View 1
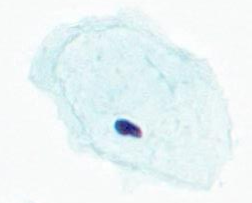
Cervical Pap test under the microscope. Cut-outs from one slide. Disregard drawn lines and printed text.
{"finding": "superficial squamous cell(s)", "category": "normal cellular component"}
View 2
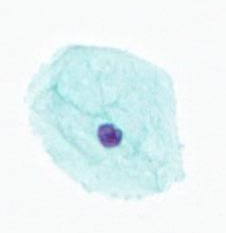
{"finding": "superficial squamous cell(s)", "category": "normal cellular component"}
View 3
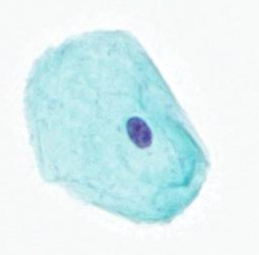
{"finding": "intermediate squamous cell(s)", "category": "normal cellular component"}
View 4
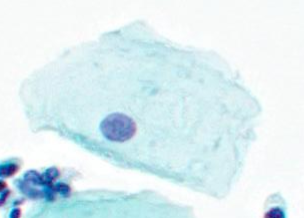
{"finding": "intermediate squamous cell(s)", "category": "normal cellular component"}
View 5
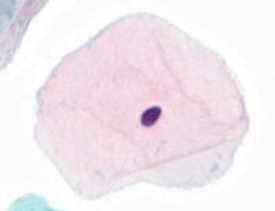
{"finding": "superficial squamous cell(s)", "category": "normal cellular component"}
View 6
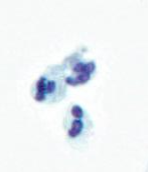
{"finding": "neutrophil(s)"}
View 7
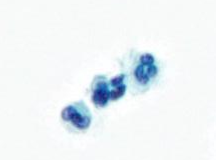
{"finding": "neutrophil(s)"}
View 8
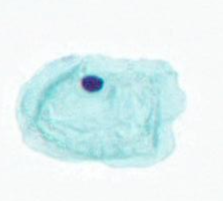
{"finding": "superficial squamous cell(s)", "category": "normal cellular component"}